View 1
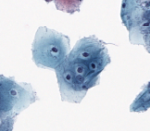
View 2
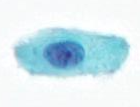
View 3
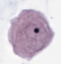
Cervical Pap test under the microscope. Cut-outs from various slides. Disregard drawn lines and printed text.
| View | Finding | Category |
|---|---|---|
| 1 | squamous cell(s) with a perinuclear halo | - |
| 2 | parabasal cell(s) | normal cellular component |
| 3 | superficial squamous cell(s) | normal cellular component |